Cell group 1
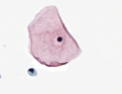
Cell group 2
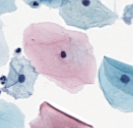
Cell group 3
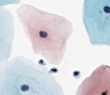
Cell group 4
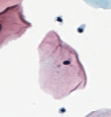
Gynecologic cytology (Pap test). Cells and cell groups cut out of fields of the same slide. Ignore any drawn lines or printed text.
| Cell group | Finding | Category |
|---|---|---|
| 1 | superficial squamous cell(s) | normal cellular component |
| 2 | superficial squamous cell(s) | normal cellular component |
| 3 | superficial squamous cell(s) | normal cellular component |
| 4 | superficial squamous cell(s) | normal cellular component |